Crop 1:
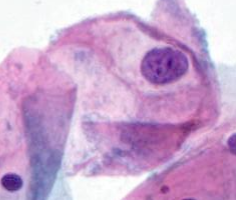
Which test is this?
Cervical cytology, Papanicolaou stain.
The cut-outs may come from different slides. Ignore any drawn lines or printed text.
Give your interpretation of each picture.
This shows atypical squamous cells of undetermined significance (ASC-US).
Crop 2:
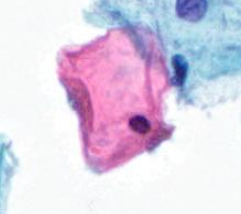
Read as superficial squamous cell(s).
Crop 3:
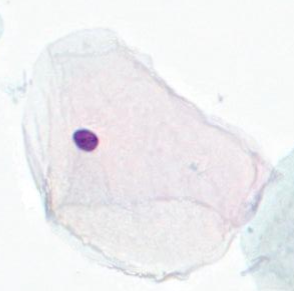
Superficial squamous cell(s).
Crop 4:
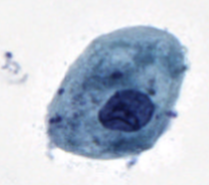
Atypical squamous cells of undetermined significance (ASC-US). Category: epithelial cell abnormality, squamous.
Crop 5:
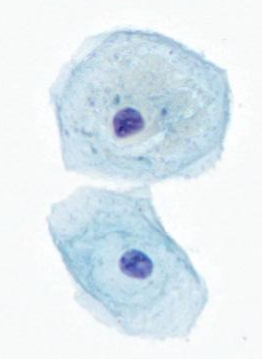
The finding here is intermediate squamous cell(s).
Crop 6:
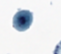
Squamous metaplasia. Category: non-neoplastic finding.
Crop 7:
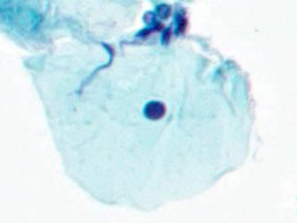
Superficial squamous cell(s). Category: normal cellular component.
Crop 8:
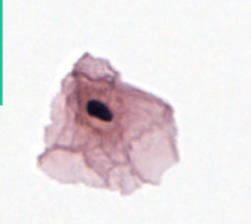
Interpretation: superficial squamous cell(s).